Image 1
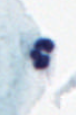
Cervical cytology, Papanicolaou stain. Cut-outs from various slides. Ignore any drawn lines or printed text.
Read as polymorphonuclear neutrophil(s).
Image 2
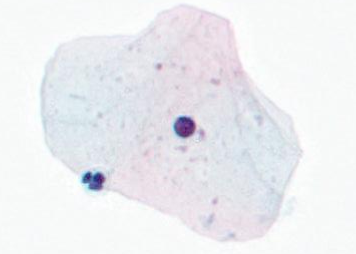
Superficial squamous cell(s). Category: normal cellular component.
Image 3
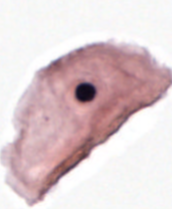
Superficial squamous cell(s).
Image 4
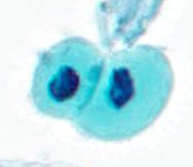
This shows squamous metaplasia.
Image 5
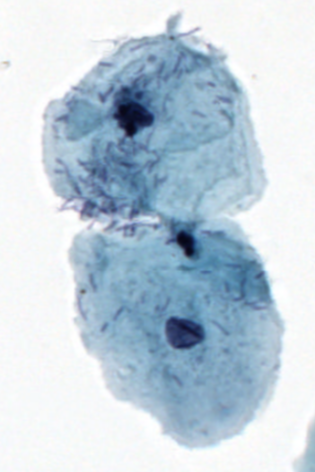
Interpretation: intermediate squamous cell(s).
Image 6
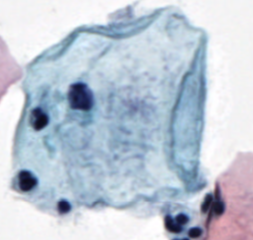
This shows superficial squamous cell(s).
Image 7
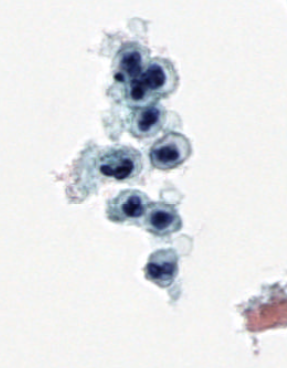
Interpretation: polymorphonuclear neutrophil(s).
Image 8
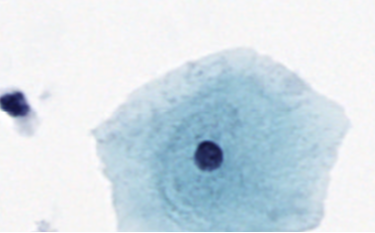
Superficial squamous cell(s).